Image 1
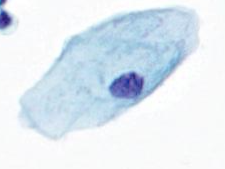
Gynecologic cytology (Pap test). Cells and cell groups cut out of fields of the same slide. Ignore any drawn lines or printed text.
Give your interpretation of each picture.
Interpretation: intermediate squamous cell(s).
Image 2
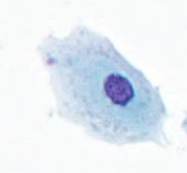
The finding here is intermediate squamous cell(s).
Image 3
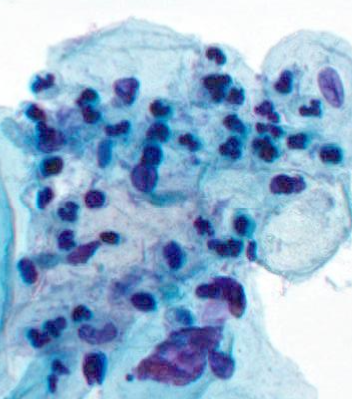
Interpretation: neutrophil(s).
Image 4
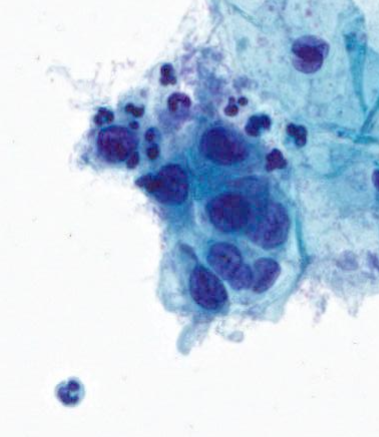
Seen here: HSIL (category: epithelial cell abnormality, squamous).